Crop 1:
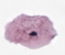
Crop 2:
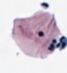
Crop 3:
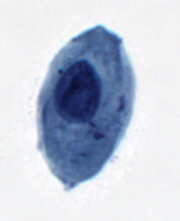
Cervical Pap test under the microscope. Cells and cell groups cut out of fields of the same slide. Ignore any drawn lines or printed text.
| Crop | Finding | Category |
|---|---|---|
| 1 | superficial squamous cell(s) | normal cellular component |
| 2 | superficial squamous cell(s) | normal cellular component |
| 3 | atypical squamous cells of undetermined significance (ASC-US) | epithelial cell abnormality, squamous |